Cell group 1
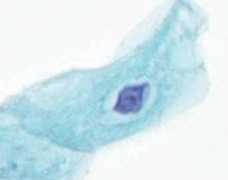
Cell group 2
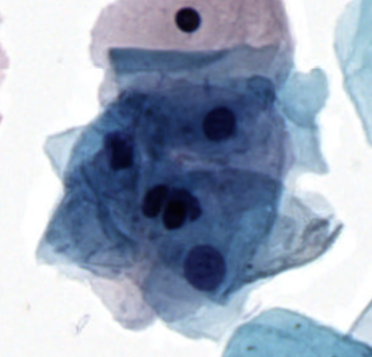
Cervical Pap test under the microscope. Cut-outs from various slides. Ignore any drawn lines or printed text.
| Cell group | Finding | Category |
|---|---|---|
| 1 | intermediate squamous cell(s) | normal cellular component |
| 2 | intermediate squamous cell(s) | normal cellular component |